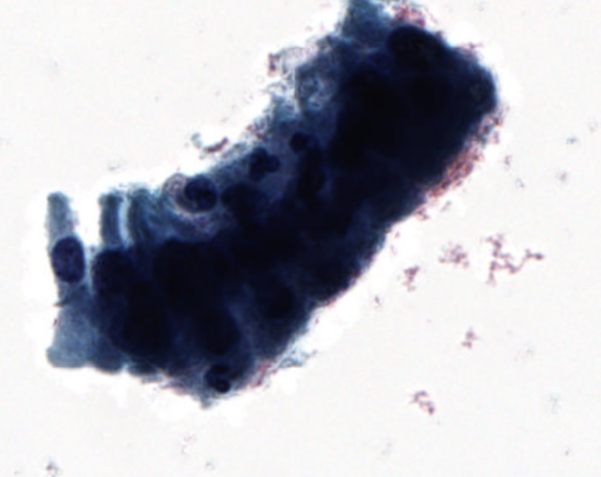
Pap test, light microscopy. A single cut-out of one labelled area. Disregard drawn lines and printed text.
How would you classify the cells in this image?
Endocervical cell(s).